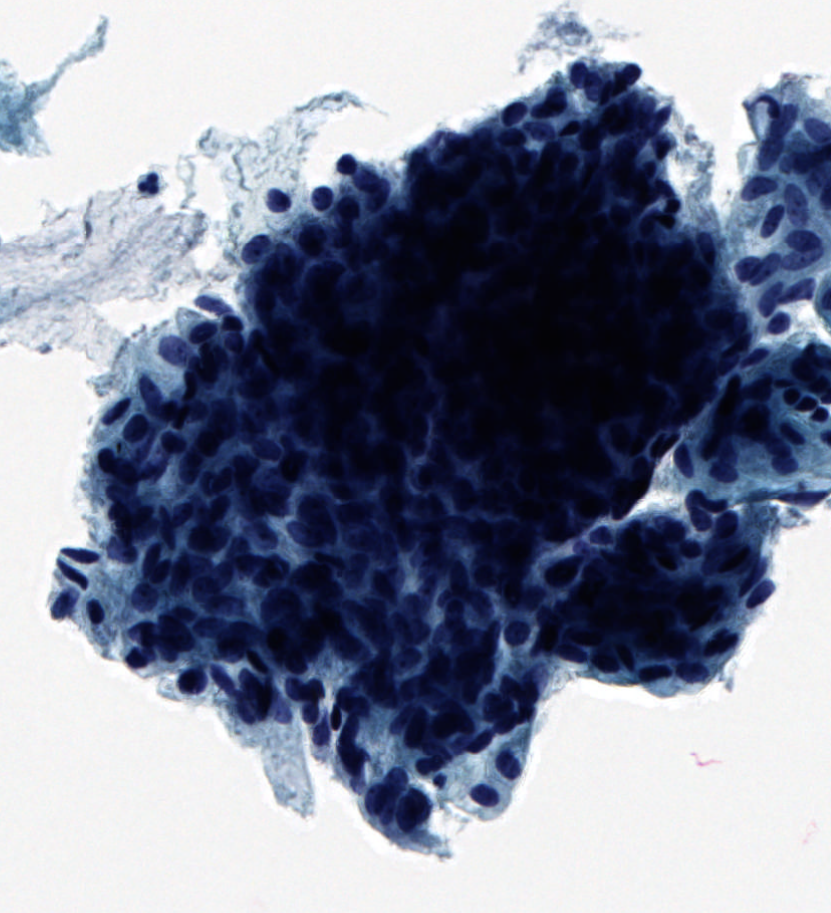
Pap test, light microscopy.
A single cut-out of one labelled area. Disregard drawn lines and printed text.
Parabasal cell(s).